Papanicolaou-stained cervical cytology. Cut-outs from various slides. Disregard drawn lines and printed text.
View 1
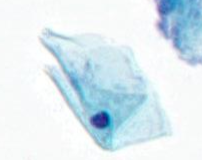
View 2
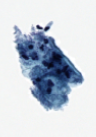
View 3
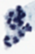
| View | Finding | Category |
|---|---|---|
| 1 | intermediate squamous cell(s) | normal cellular component |
| 2 | polymorphonuclear neutrophil(s) | - |
| 3 | polymorphonuclear neutrophil(s) | - |